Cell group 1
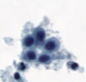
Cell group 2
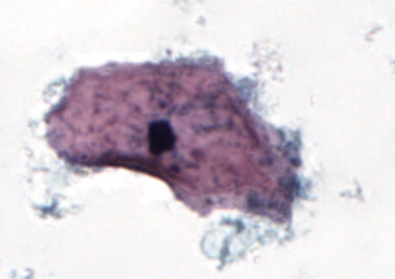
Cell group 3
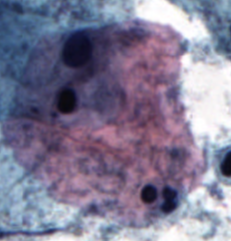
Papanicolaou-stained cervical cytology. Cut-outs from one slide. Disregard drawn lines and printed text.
Cell group 1: squamous metaplasia
Cell group 2: superficial squamous cell(s)
Cell group 3: superficial squamous cell(s)